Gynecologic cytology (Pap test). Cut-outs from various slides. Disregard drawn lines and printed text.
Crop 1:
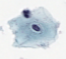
{"finding": "squamous cell(s) with a perinuclear halo"}
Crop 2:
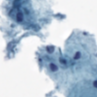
{"finding": "Trichomonas vaginalis", "category": "organism"}
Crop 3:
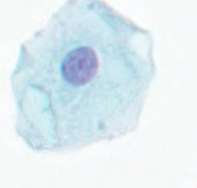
{"finding": "intermediate squamous cell(s)", "category": "normal cellular component"}
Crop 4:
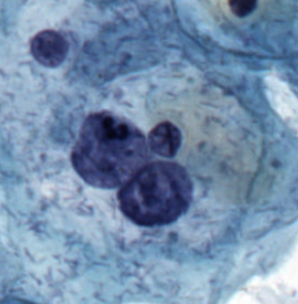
{"finding": "LSIL", "category": "epithelial cell abnormality, squamous"}
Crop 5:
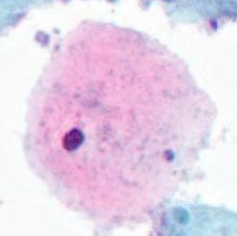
{"finding": "superficial squamous cell(s)", "category": "normal cellular component"}
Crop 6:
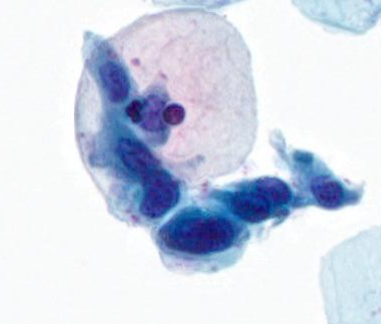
{"finding": "HSIL", "category": "epithelial cell abnormality, squamous"}
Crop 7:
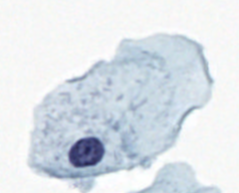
{"finding": "intermediate squamous cell(s)", "category": "normal cellular component"}
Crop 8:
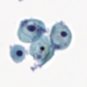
{"finding": "parabasal cell(s)", "category": "normal cellular component"}